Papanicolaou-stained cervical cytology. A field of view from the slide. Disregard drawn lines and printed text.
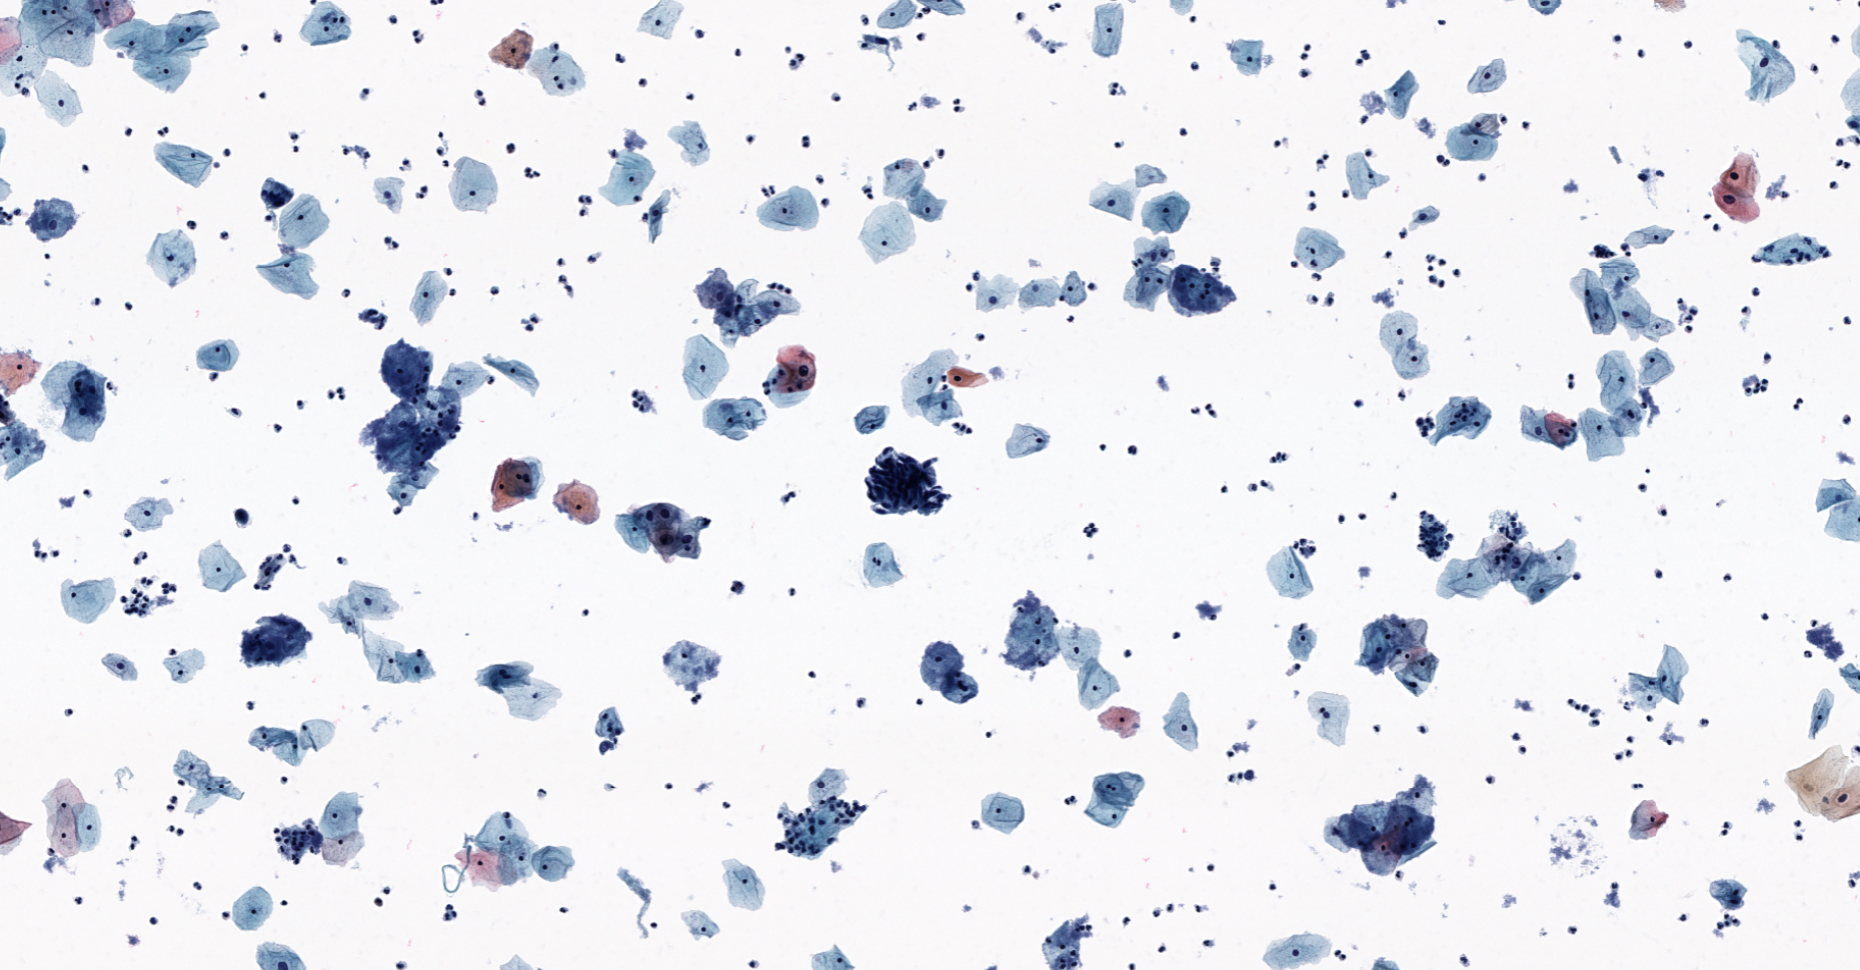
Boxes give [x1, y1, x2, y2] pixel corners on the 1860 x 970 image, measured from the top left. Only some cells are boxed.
1. Superficial squamous cell(s): [487, 449, 629, 552]
2. Polymorphonuclear neutrophil(s): [717, 566, 757, 615]
3. Endocervical cell(s): [846, 414, 1001, 547]
4. Polymorphonuclear neutrophil(s): [1122, 434, 1162, 475]